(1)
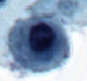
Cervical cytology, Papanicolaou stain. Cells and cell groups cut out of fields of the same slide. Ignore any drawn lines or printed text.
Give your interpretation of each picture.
Seen here: atypical squamous cells, cannot exclude HSIL (ASC-H) (category: epithelial cell abnormality, squamous).
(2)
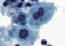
Interpretation: atypical squamous cells, cannot exclude HSIL (ASC-H).
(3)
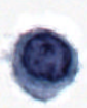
Seen here: high-grade squamous intraepithelial lesion (HSIL) (category: epithelial cell abnormality, squamous).
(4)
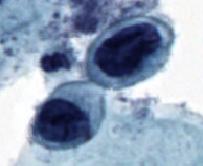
The finding here is high-grade squamous intraepithelial lesion (HSIL).
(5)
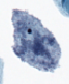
Gardnerella vaginalis. Category: organism.
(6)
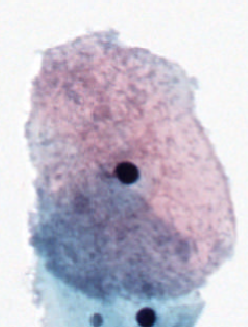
Gardnerella vaginalis. Category: organism.
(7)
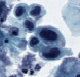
The finding here is high-grade squamous intraepithelial lesion (HSIL).
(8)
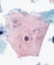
Interpretation: superficial squamous cell(s).